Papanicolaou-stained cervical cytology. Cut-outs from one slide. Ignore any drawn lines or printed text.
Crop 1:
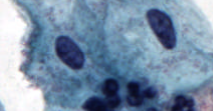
{"finding": "intermediate squamous cell(s)", "category": "normal cellular component"}
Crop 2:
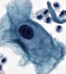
{"finding": "ASC-US", "category": "epithelial cell abnormality, squamous"}
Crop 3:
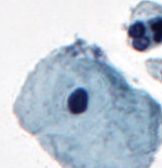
{"finding": "intermediate squamous cell(s)", "category": "normal cellular component"}